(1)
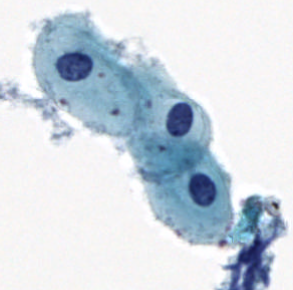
Gynecologic cytology (Pap test).
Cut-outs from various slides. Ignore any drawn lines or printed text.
Intermediate squamous cell(s).
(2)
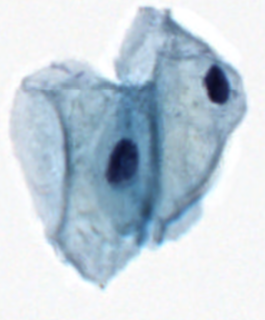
Read as intermediate squamous cell(s).
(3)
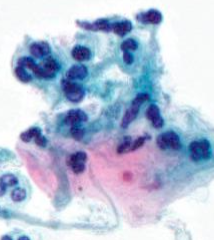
This shows neutrophil(s).
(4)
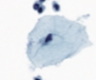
Read as superficial squamous cell(s).
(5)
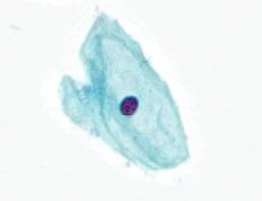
Superficial squamous cell(s).
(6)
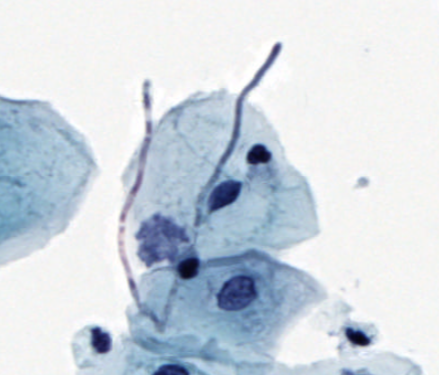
Interpretation: fungal organisms morphologically consistent with Candida spp.
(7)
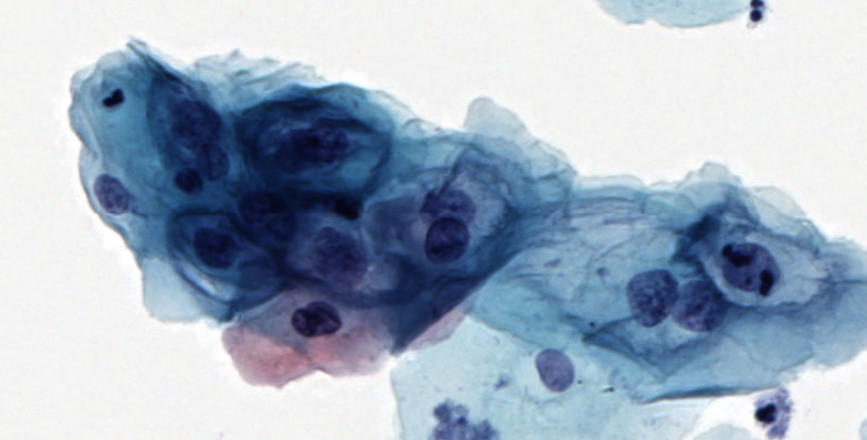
Low-grade squamous intraepithelial lesion (LSIL).
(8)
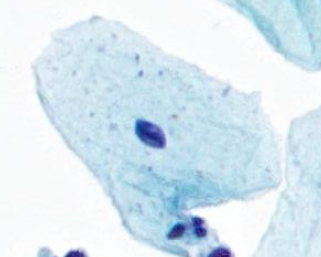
Seen here: superficial squamous cell(s) (category: normal cellular component).